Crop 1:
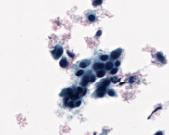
Cervical cytology, Papanicolaou stain.
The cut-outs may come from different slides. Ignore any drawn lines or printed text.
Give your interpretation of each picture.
Seen here: squamous cell carcinoma (category: epithelial cell abnormality, squamous).
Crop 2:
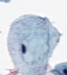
The finding here is intermediate squamous cell(s).
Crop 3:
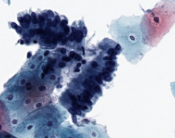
Endocervical cell(s). Category: normal cellular component.
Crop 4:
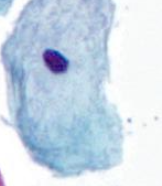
The finding here is superficial squamous cell(s).
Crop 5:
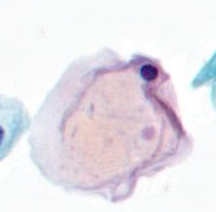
The finding here is superficial squamous cell(s).
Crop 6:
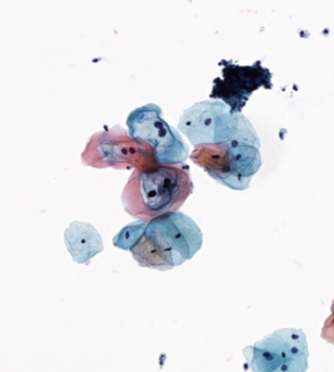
This shows LSIL.